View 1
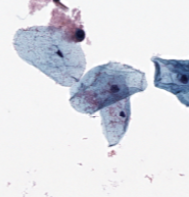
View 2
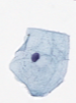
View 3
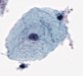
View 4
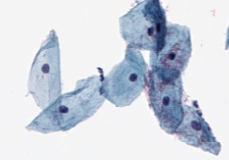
Cervical Pap test under the microscope.
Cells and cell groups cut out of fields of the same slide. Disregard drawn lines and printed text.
View 1: intermediate squamous cell(s)
View 2: intermediate squamous cell(s)
View 3: intermediate squamous cell(s)
View 4: intermediate squamous cell(s)